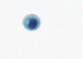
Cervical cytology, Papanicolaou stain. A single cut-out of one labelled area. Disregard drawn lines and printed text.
Finding: parabasal cell(s)
Category: normal cellular component